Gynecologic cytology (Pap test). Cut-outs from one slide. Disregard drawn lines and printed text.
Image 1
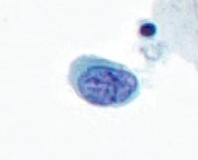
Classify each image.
High-grade squamous intraepithelial lesion (HSIL).
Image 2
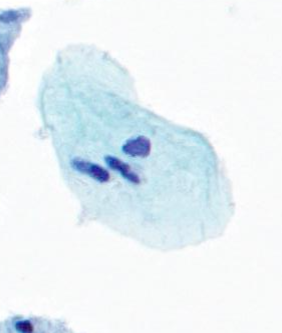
Seen here: intermediate squamous cell(s) (category: normal cellular component).
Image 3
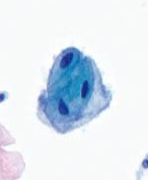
ASC-US.
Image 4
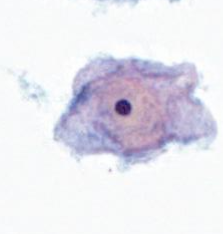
This shows superficial squamous cell(s).
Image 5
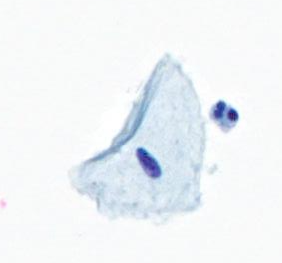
Interpretation: superficial squamous cell(s).